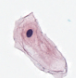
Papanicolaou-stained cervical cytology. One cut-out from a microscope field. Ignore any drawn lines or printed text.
Finding: superficial squamous cell(s)
Category: normal cellular component